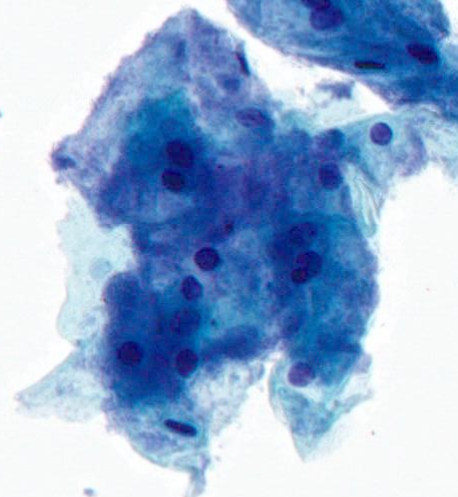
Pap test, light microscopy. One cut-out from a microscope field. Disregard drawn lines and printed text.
Gardnerella vaginalis (shift in flora suggestive of bacterial vaginosis).